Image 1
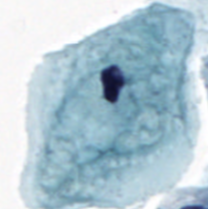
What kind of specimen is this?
Cervical cytology, Papanicolaou stain.
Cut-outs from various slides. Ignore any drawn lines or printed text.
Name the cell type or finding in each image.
Seen here: superficial squamous cell(s) (category: normal cellular component).
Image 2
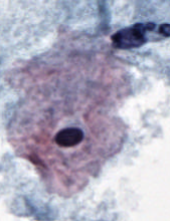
Read as superficial squamous cell(s).
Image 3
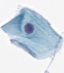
Read as intermediate squamous cell(s).
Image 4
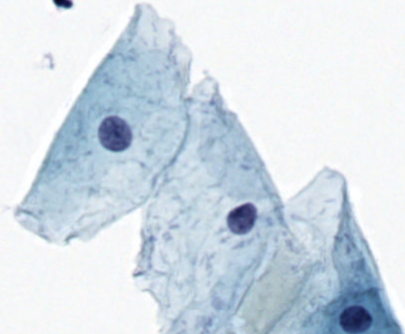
Intermediate squamous cell(s).
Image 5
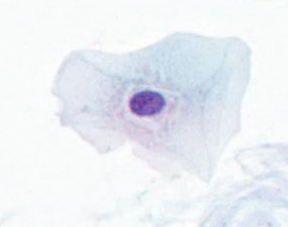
Interpretation: intermediate squamous cell(s).
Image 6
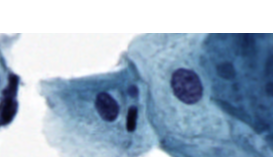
Read as intermediate squamous cell(s).